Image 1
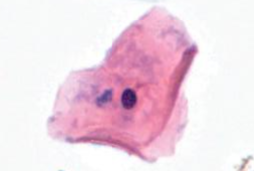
Cervical Pap test under the microscope.
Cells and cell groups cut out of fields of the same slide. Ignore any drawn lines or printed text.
This shows superficial squamous cell(s).
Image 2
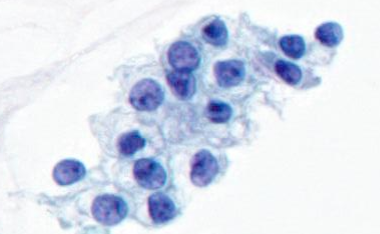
This shows endocervical glandular cell(s).
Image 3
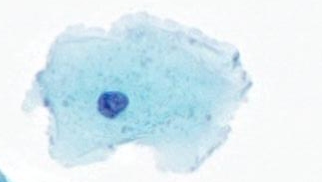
Intermediate squamous cell(s). Category: normal cellular component.